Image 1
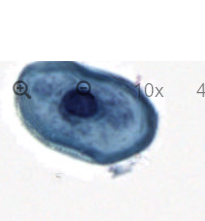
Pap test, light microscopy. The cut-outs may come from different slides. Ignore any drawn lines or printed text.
{"finding": "ASC-US", "category": "epithelial cell abnormality, squamous"}
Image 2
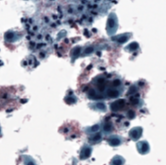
{"finding": "parabasal cell(s)", "category": "normal cellular component"}
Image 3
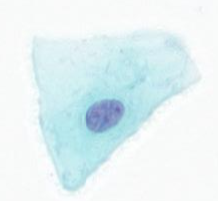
{"finding": "intermediate squamous cell(s)", "category": "normal cellular component"}
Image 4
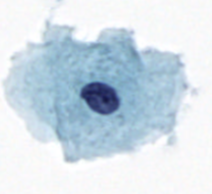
{"finding": "intermediate squamous cell(s)", "category": "normal cellular component"}